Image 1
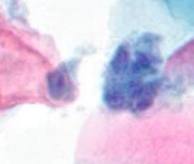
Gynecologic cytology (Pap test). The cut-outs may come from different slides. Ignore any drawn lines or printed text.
Seen here: Trichomonas vaginalis (category: organism).
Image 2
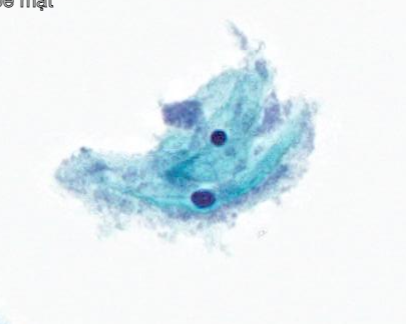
Gardnerella vaginalis.
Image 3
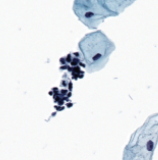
The finding here is polymorphonuclear neutrophil(s).
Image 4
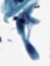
The finding here is squamous cell(s) with repair.
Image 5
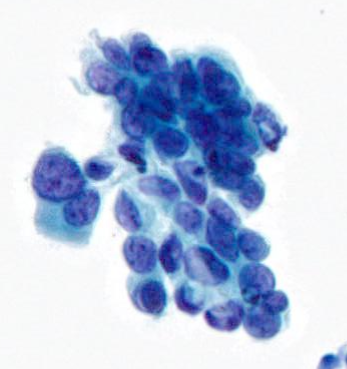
Read as atypical glandular cells, favor neoplastic (AGC-FN).
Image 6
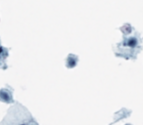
Read as Trichomonas vaginalis.